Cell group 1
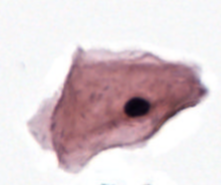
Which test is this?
Papanicolaou-stained cervical cytology.
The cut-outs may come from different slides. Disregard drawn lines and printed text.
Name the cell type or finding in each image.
The finding here is superficial squamous cell(s).
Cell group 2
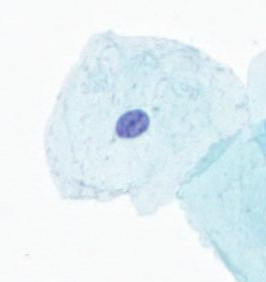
The finding here is intermediate squamous cell(s).
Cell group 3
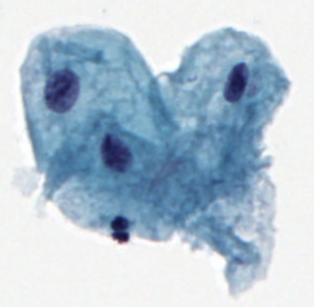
Intermediate squamous cell(s).
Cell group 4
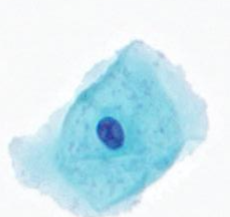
The finding here is intermediate squamous cell(s).
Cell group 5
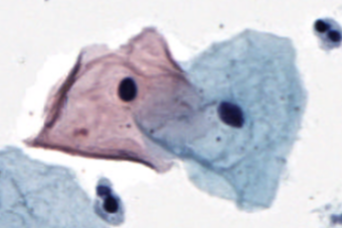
Read as superficial squamous cell(s).